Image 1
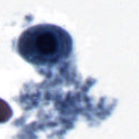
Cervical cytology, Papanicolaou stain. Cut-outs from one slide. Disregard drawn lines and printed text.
Interpretation: basal cell(s).
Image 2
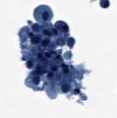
Read as parabasal cell(s).
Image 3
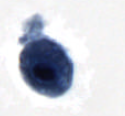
The finding here is basal cell(s).
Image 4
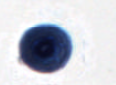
The finding here is basal cell(s).
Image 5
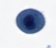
This shows parabasal cell(s).